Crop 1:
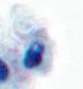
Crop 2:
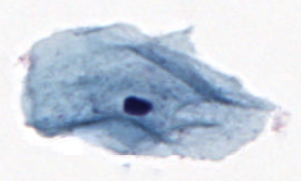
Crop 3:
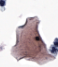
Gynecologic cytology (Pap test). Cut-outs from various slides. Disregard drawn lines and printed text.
{"crop_1": "neutrophil(s)", "crop_2": "superficial squamous cell(s)", "crop_3": "superficial squamous cell(s)"}